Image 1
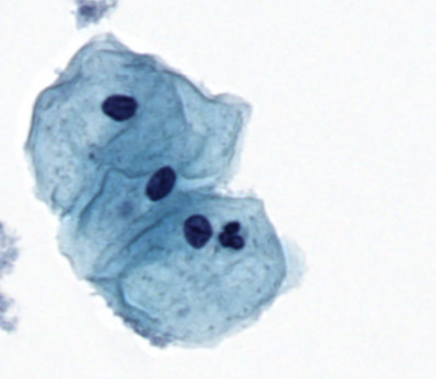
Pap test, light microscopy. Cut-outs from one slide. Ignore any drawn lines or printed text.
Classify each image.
Interpretation: intermediate squamous cell(s).
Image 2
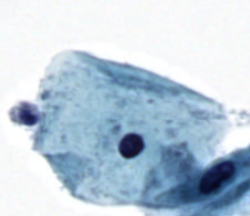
This shows superficial squamous cell(s).
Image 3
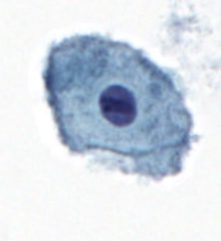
Read as intermediate squamous cell(s).